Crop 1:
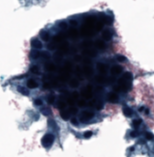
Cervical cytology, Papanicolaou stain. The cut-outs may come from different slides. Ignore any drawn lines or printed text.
Endocervical glandular cell(s).
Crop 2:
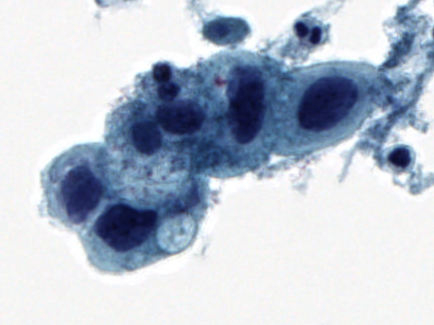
Interpretation: HSIL.
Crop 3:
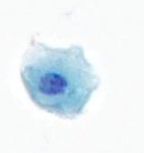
Seen here: parabasal cell(s) (category: normal cellular component).
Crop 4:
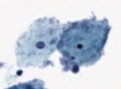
The finding here is Gardnerella vaginalis.
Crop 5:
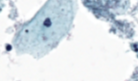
Seen here: superficial squamous cell(s) (category: normal cellular component).